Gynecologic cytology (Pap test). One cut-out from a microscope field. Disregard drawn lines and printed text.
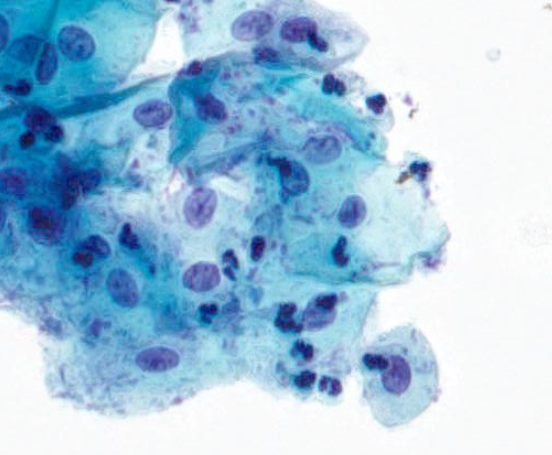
The finding here is Gardnerella vaginalis (shift in flora suggestive of bacterial vaginosis).